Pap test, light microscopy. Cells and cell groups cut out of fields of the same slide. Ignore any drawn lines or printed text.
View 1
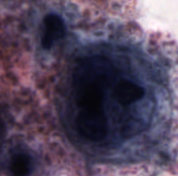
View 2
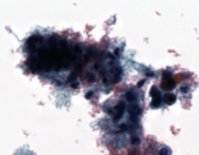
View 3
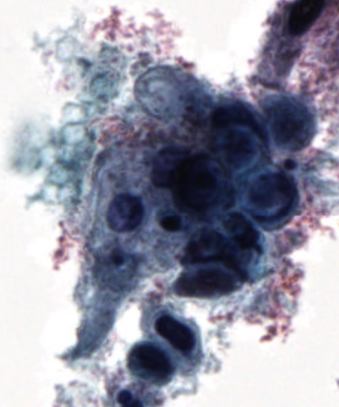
View 1: squamous cell carcinoma (SCC)
View 2: squamous cell carcinoma (SCC)
View 3: squamous cell carcinoma (SCC)